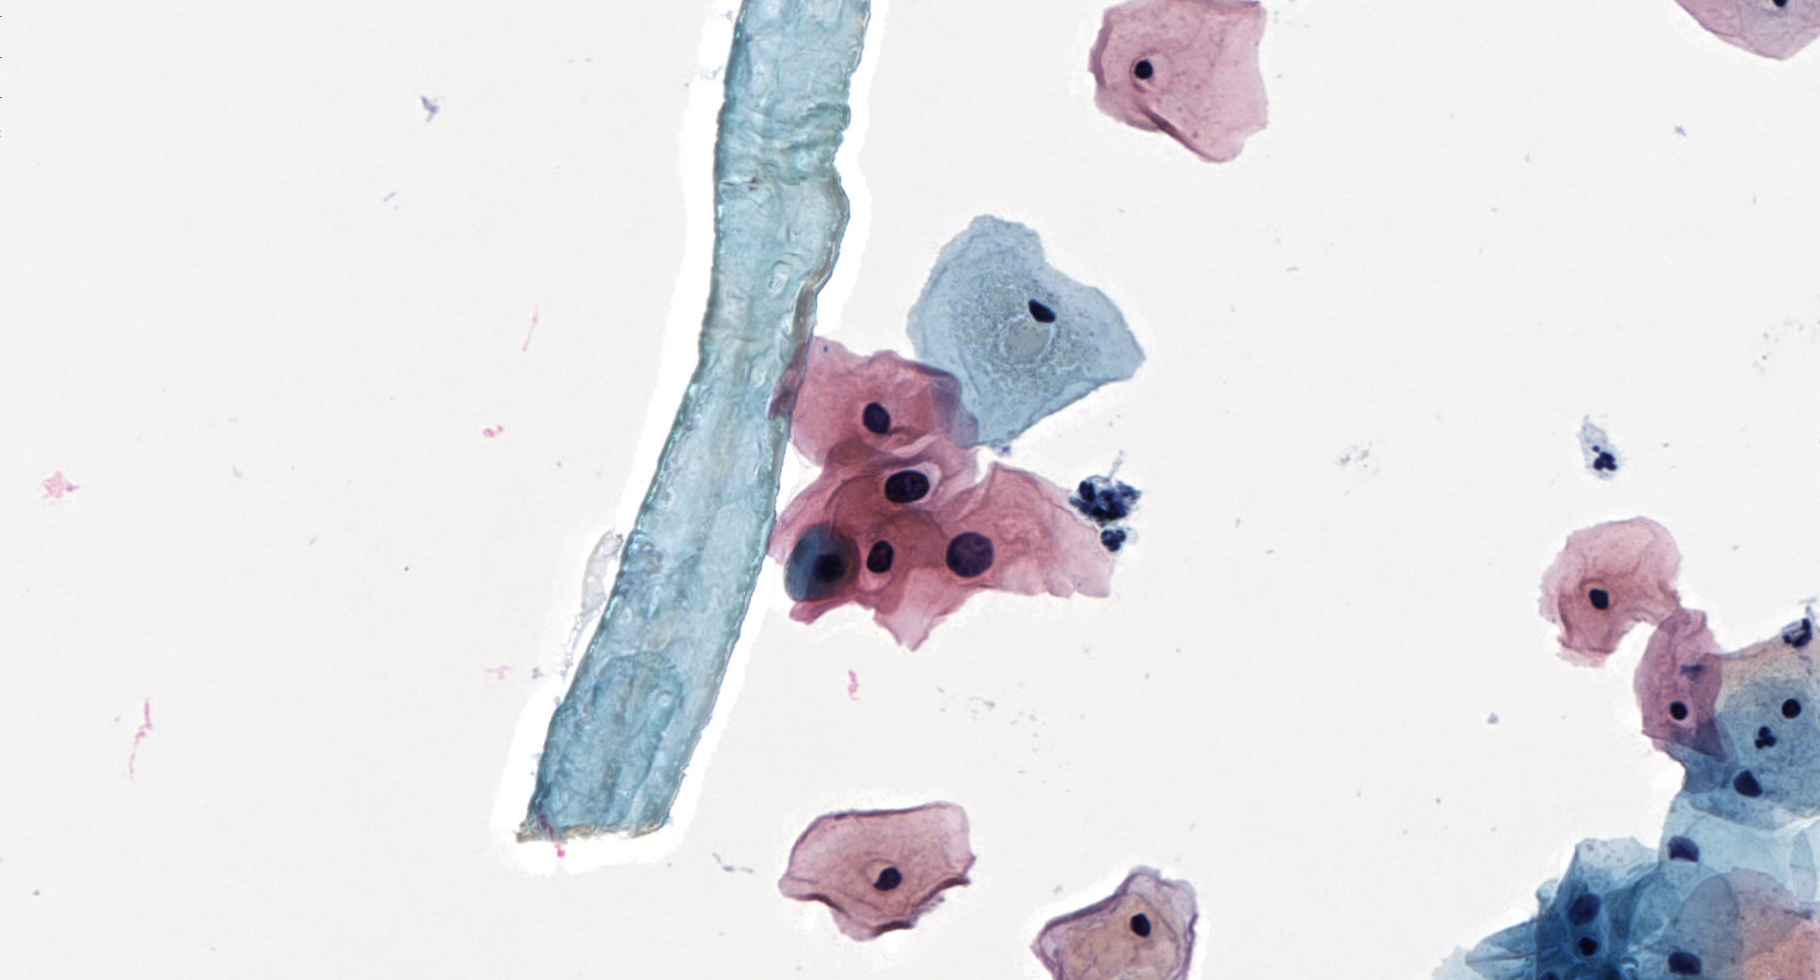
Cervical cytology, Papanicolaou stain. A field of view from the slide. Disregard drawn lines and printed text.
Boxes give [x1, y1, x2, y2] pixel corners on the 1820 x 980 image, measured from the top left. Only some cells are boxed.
Superficial squamous cell(s) at [770, 783, 989, 961]
Superficial squamous cell(s) at [1526, 486, 1709, 673]